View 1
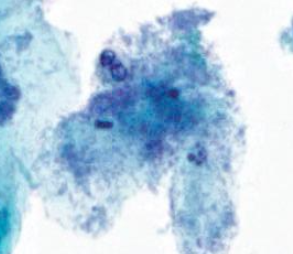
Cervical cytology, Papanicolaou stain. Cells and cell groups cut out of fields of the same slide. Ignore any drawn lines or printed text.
{"finding": "Gardnerella vaginalis", "category": "organism"}
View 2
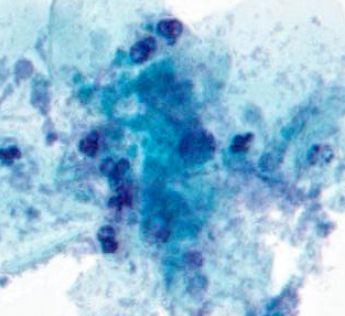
{"finding": "Gardnerella vaginalis", "category": "organism"}
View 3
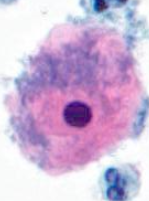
{"finding": "Gardnerella vaginalis", "category": "organism"}